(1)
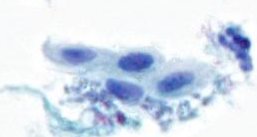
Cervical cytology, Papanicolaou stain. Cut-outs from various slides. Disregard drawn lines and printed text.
Interpretation: basal cell(s).
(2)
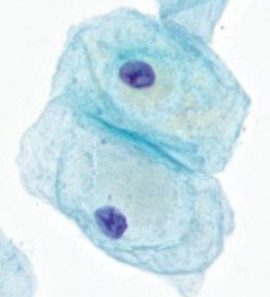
This shows intermediate squamous cell(s).
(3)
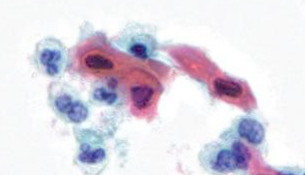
Interpretation: squamous cell carcinoma.